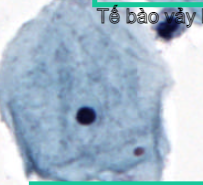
Gynecologic cytology (Pap test).
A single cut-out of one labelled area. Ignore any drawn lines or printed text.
The finding here is superficial squamous cell(s).